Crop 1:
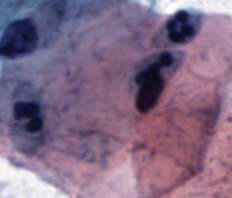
Papanicolaou-stained cervical cytology.
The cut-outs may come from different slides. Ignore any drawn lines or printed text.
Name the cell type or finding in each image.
The finding here is superficial squamous cell(s).
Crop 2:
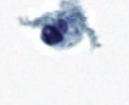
Interpretation: polymorphonuclear neutrophil(s).
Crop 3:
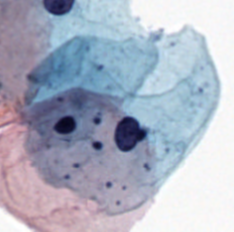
Seen here: intermediate squamous cell(s) (category: normal cellular component).
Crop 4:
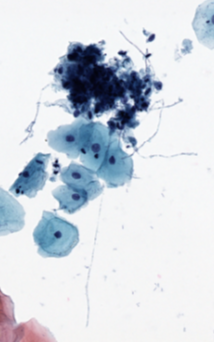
The finding here is Candida spp.